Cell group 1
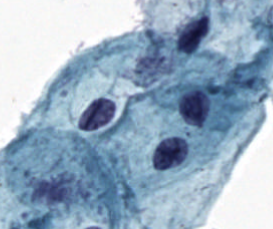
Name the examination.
Papanicolaou-stained cervical cytology.
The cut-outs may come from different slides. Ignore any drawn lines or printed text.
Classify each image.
Read as intermediate squamous cell(s).
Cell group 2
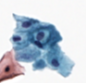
LSIL.
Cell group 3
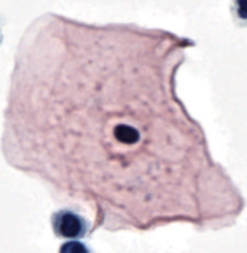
This shows superficial squamous cell(s).
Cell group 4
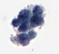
HSIL.